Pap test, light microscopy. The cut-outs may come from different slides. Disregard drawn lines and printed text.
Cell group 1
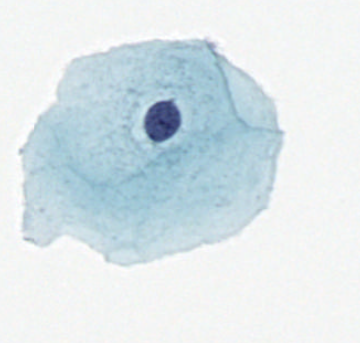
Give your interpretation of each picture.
Seen here: intermediate squamous cell(s) (category: normal cellular component).
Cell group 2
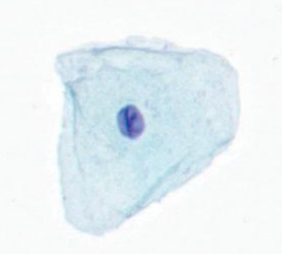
Read as intermediate squamous cell(s).
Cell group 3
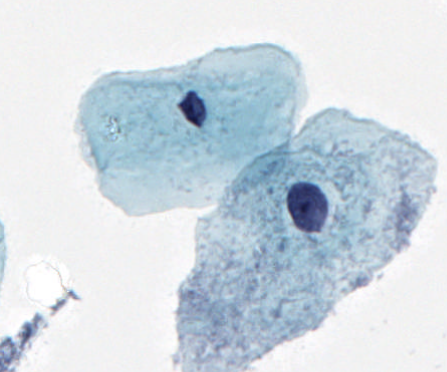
Interpretation: intermediate squamous cell(s).
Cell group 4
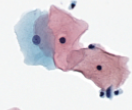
Superficial squamous cell(s).
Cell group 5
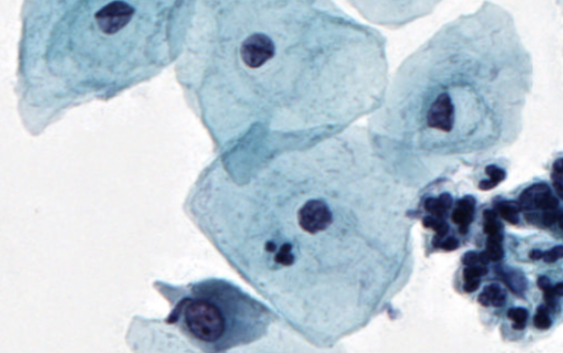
This shows intermediate squamous cell(s).